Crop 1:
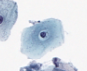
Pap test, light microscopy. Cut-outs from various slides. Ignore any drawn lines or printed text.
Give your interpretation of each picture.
Squamous cell(s) with a perinuclear halo.
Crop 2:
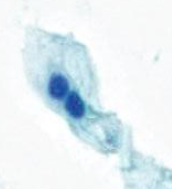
Squamous metaplasia.
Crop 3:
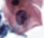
Atypical squamous cells of undetermined significance (ASC-US). Category: epithelial cell abnormality, squamous.
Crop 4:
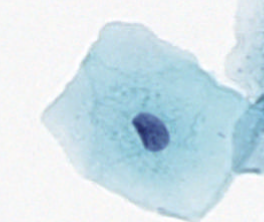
Interpretation: intermediate squamous cell(s).
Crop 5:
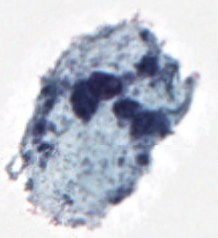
Interpretation: intermediate squamous cell(s).
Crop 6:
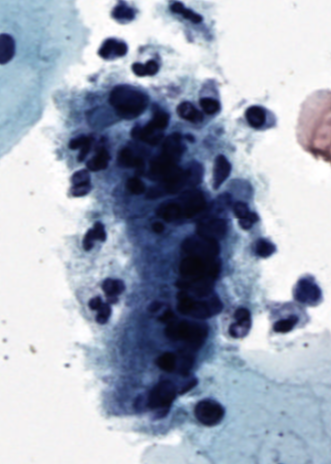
Read as endocervical glandular cell(s).
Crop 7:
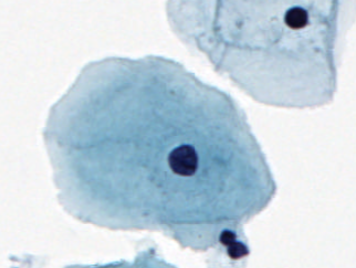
Seen here: intermediate squamous cell(s) (category: normal cellular component).
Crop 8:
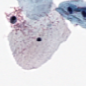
Seen here: superficial squamous cell(s) (category: normal cellular component).